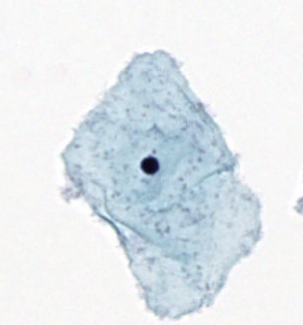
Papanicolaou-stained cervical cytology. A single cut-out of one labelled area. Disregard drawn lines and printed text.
Read as superficial squamous cell(s).